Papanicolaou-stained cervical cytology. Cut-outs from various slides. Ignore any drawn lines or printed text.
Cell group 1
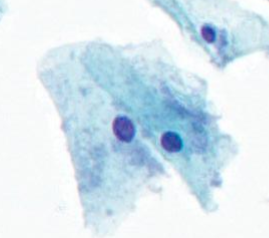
Gardnerella vaginalis.
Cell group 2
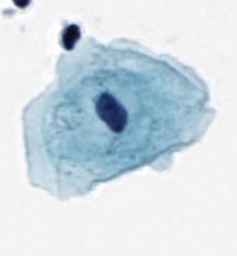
Intermediate squamous cell(s).
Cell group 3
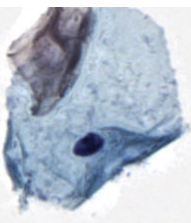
Interpretation: intermediate squamous cell(s).
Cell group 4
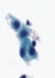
The finding here is squamous metaplasia.
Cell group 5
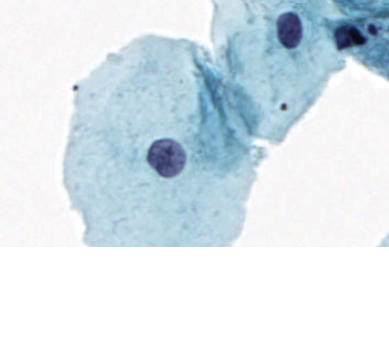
The finding here is intermediate squamous cell(s).